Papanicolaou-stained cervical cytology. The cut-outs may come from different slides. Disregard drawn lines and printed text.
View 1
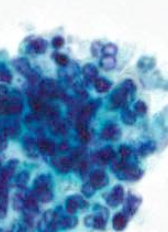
Finding: polymorphonuclear neutrophil(s)
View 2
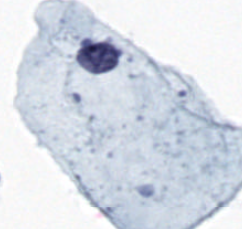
Finding: intermediate squamous cell(s)
Category: normal cellular component
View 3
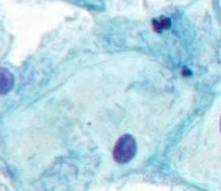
Finding: intermediate squamous cell(s)
Category: normal cellular component
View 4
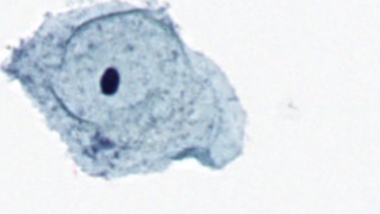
Finding: superficial squamous cell(s)
Category: normal cellular component
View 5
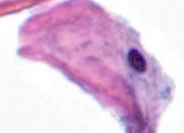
Finding: superficial squamous cell(s)
Category: normal cellular component
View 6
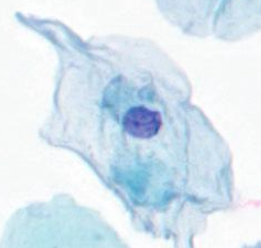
Finding: intermediate squamous cell(s)
Category: normal cellular component